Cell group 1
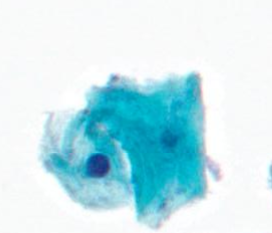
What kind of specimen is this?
Cervical cytology, Papanicolaou stain.
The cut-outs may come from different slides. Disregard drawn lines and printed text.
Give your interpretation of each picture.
Superficial squamous cell(s).
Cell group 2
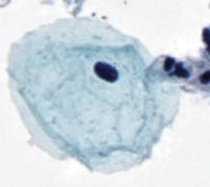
Interpretation: intermediate squamous cell(s).
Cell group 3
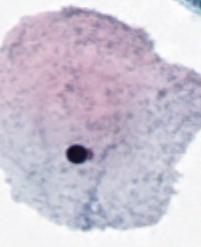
The finding here is superficial squamous cell(s).
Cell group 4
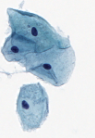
Interpretation: intermediate squamous cell(s).